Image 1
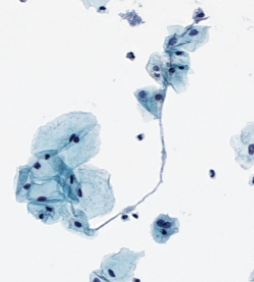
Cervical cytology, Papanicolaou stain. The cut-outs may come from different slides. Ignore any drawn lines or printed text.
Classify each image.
Candida spp.
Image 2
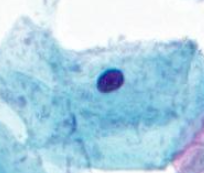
The finding here is superficial squamous cell(s).
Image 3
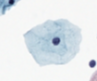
Interpretation: superficial squamous cell(s).
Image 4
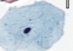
Seen here: superficial squamous cell(s) (category: normal cellular component).
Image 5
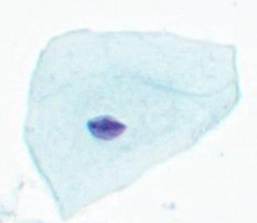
Intermediate squamous cell(s). Category: normal cellular component.
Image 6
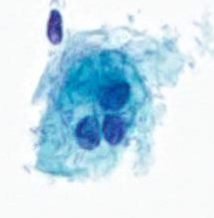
Interpretation: atypical squamous cells of undetermined significance (ASC-US).